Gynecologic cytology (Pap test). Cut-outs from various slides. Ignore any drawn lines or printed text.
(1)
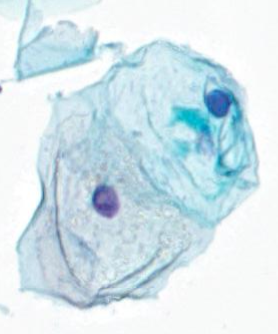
Finding: intermediate squamous cell(s)
Category: normal cellular component
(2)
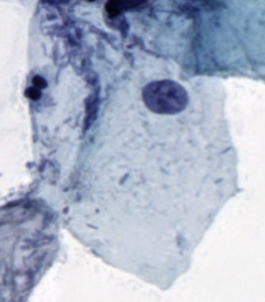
Finding: intermediate squamous cell(s)
Category: normal cellular component
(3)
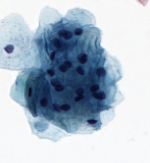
Finding: intermediate squamous cell(s)
Category: normal cellular component
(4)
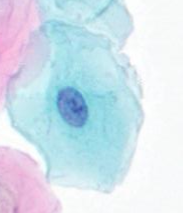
Finding: intermediate squamous cell(s)
Category: normal cellular component
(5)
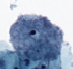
Finding: Gardnerella vaginalis (shift in flora suggestive of bacterial vaginosis)
Category: organism
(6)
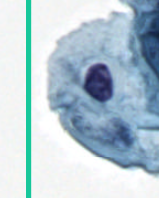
Finding: intermediate squamous cell(s)
Category: normal cellular component
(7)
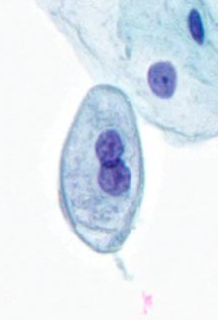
Finding: atypical squamous cells of undetermined significance (ASC-US)
Category: epithelial cell abnormality, squamous
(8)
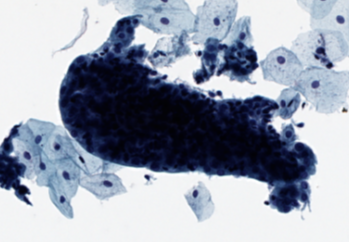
Finding: parabasal cell(s)
Category: normal cellular component